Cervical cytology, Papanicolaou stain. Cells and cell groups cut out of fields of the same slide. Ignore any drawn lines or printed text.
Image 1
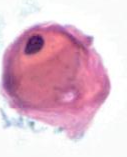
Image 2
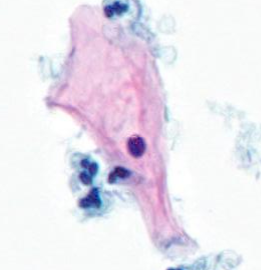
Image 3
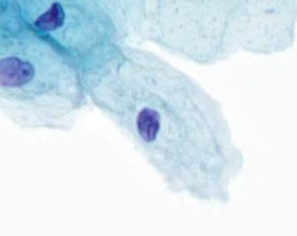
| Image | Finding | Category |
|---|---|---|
| 1 | superficial squamous cell(s) | normal cellular component |
| 2 | superficial squamous cell(s) | normal cellular component |
| 3 | intermediate squamous cell(s) | normal cellular component |